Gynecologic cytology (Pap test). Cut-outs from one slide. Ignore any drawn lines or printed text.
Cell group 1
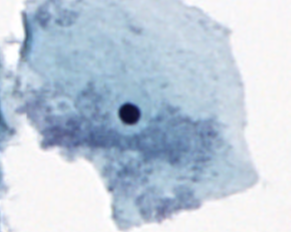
Interpretation: superficial squamous cell(s).
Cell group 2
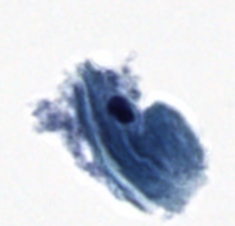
Interpretation: Gardnerella vaginalis.
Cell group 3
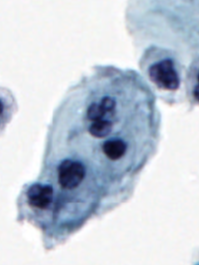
Seen here: superficial squamous cell(s) (category: normal cellular component).
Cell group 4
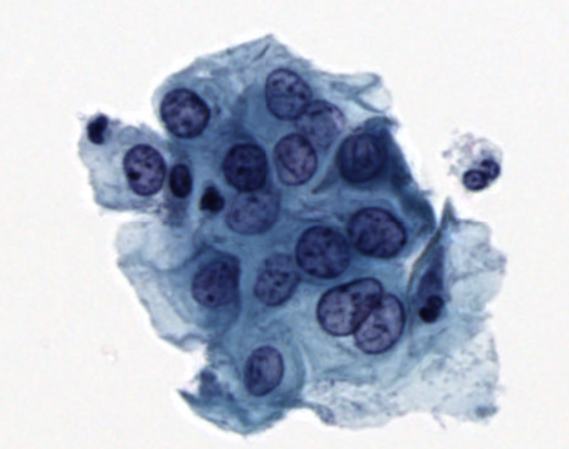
Interpretation: LSIL.
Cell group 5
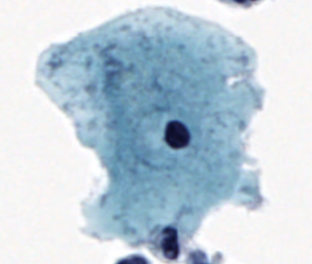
Superficial squamous cell(s).
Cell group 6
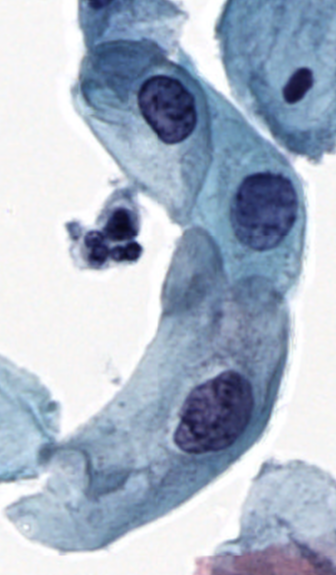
Interpretation: LSIL.
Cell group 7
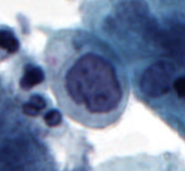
This shows HSIL.
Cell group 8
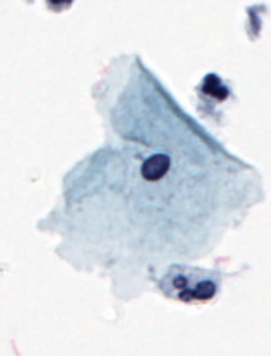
Superficial squamous cell(s). Category: normal cellular component.